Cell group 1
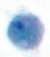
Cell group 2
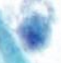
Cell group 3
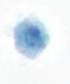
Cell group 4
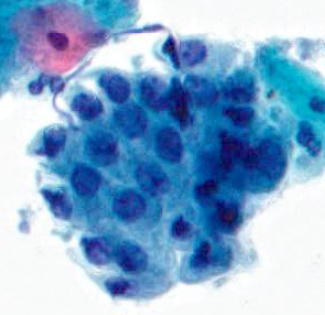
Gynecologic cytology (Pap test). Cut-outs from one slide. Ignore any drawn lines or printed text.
Cell group 1: Trichomonas vaginalis
Cell group 2: Trichomonas vaginalis
Cell group 3: Trichomonas vaginalis
Cell group 4: endocervical glandular cell(s)